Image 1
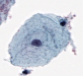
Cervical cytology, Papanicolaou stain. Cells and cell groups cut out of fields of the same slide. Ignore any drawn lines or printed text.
Intermediate squamous cell(s). Category: normal cellular component.
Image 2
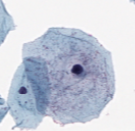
This shows intermediate squamous cell(s).
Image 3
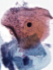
The finding here is superficial squamous cell(s).